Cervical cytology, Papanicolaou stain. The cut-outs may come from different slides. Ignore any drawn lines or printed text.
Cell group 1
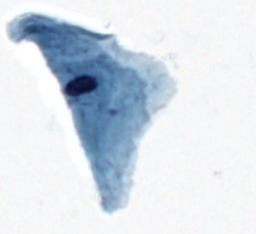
The finding here is superficial squamous cell(s).
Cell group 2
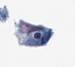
This shows squamous cell(s) with a perinuclear halo.
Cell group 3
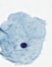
Interpretation: superficial squamous cell(s).
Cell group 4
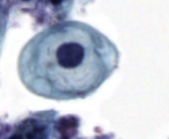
Parabasal cell(s).
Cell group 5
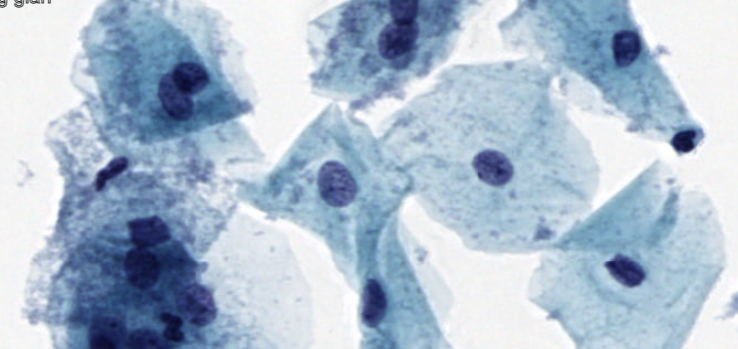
Interpretation: intermediate squamous cell(s).
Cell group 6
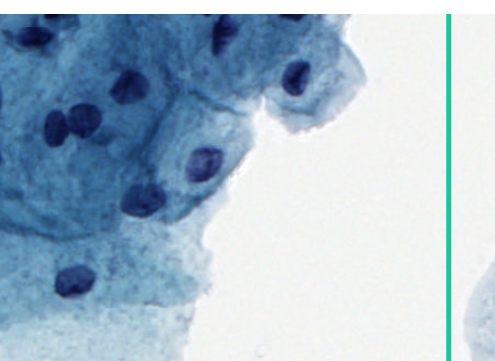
This shows intermediate squamous cell(s).
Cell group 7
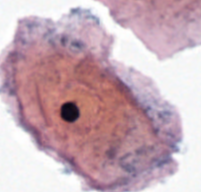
Seen here: superficial squamous cell(s) (category: normal cellular component).
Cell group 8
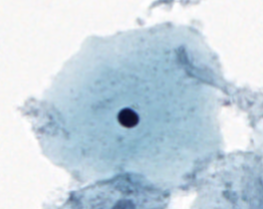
Interpretation: intermediate squamous cell(s).